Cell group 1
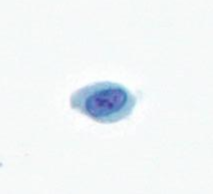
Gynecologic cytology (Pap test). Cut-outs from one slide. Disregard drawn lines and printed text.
This shows squamous metaplasia.
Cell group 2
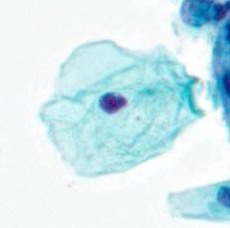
Superficial squamous cell(s).
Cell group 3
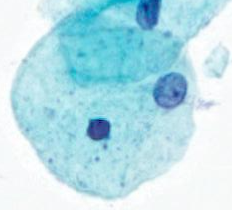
Superficial squamous cell(s). Category: normal cellular component.